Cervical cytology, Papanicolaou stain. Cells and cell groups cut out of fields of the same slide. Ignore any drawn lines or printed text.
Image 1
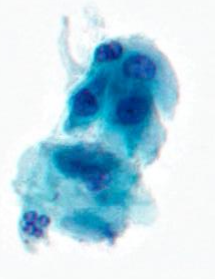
{"finding": "squamous metaplasia", "category": "non-neoplastic finding"}
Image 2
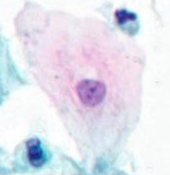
{"finding": "superficial squamous cell(s)", "category": "normal cellular component"}
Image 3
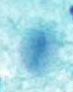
{"finding": "Trichomonas vaginalis", "category": "organism"}
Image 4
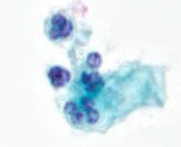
{"finding": "neutrophil(s)"}
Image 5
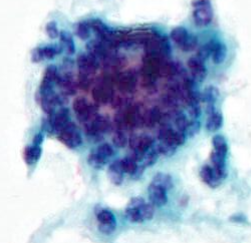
{"finding": "neutrophil(s)"}
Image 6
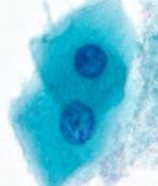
{"finding": "squamous metaplasia", "category": "non-neoplastic finding"}
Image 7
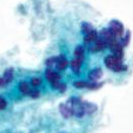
{"finding": "neutrophil(s)"}
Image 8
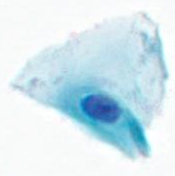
{"finding": "intermediate squamous cell(s)", "category": "normal cellular component"}